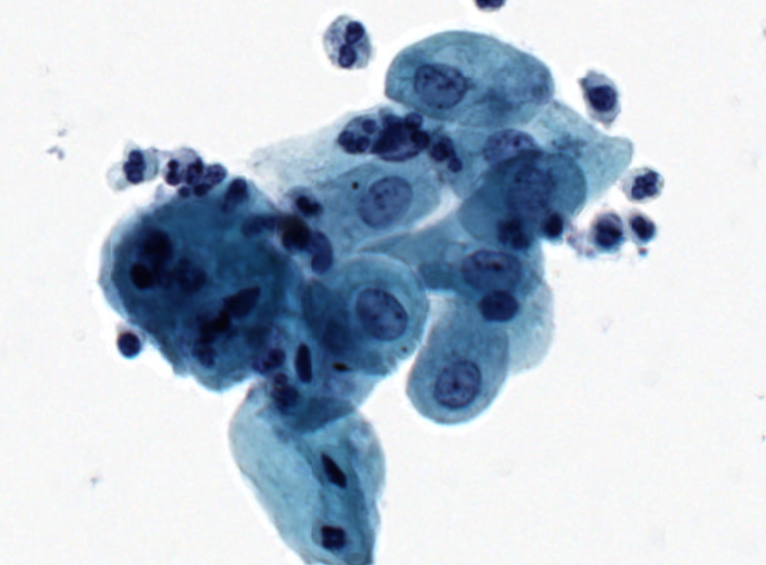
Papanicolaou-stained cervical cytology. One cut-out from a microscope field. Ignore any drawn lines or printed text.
Read as squamous cell(s) with repair.